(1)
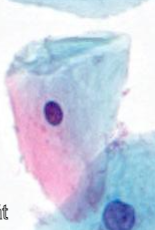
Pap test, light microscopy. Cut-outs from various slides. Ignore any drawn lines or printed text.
Finding: superficial squamous cell(s)
Category: normal cellular component
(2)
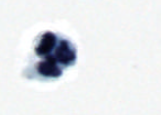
Finding: polymorphonuclear neutrophil(s)